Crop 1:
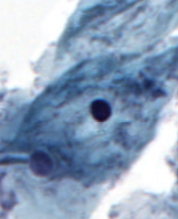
Pap test, light microscopy.
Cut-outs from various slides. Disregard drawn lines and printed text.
Read as superficial squamous cell(s).
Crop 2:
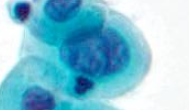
Seen here: atypical squamous cells, cannot exclude HSIL (ASC-H) (category: epithelial cell abnormality, squamous).
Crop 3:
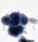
Atypical glandular cells, NOS. Category: epithelial cell abnormality, glandular.
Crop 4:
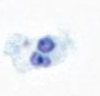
Interpretation: neutrophil(s).
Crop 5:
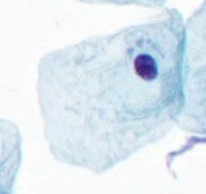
Seen here: intermediate squamous cell(s) (category: normal cellular component).
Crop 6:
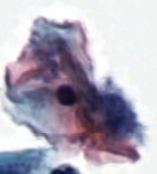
The finding here is superficial squamous cell(s).
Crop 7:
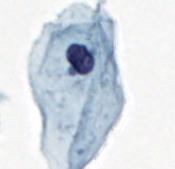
This shows intermediate squamous cell(s).
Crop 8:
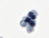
Neutrophil(s).